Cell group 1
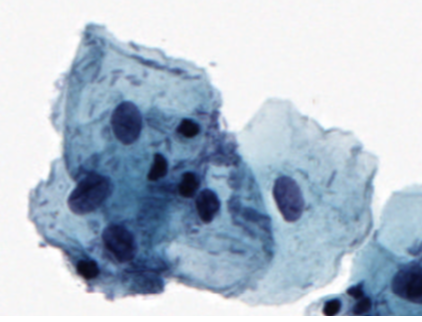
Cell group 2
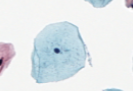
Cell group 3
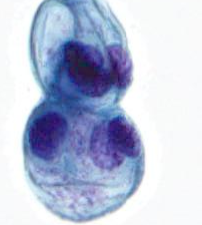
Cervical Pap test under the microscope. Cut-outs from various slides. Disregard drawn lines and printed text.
Cell group 1: intermediate squamous cell(s)
Cell group 2: superficial squamous cell(s)
Cell group 3: ASC-US